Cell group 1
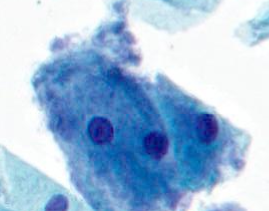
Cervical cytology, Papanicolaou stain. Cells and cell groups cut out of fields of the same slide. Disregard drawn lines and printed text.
{"finding": "Gardnerella vaginalis", "category": "organism"}
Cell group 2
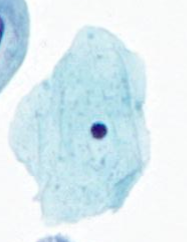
{"finding": "superficial squamous cell(s)", "category": "normal cellular component"}
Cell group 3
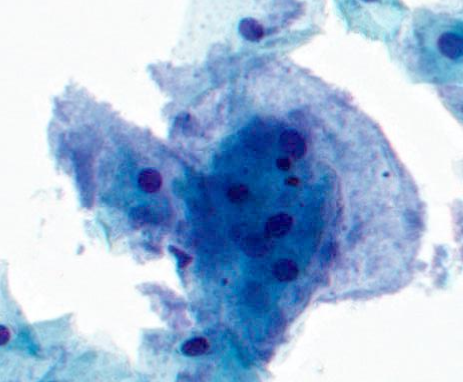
{"finding": "Gardnerella vaginalis", "category": "organism"}